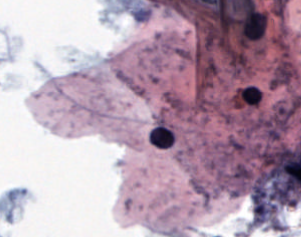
Cervical cytology, Papanicolaou stain.
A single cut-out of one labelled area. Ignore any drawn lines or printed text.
Interpretation: superficial squamous cell(s).